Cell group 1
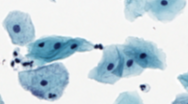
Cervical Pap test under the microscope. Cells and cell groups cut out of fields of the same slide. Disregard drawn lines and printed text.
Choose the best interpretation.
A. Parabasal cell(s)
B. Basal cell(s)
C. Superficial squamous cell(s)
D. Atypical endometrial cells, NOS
C. Superficial squamous cell(s)
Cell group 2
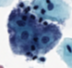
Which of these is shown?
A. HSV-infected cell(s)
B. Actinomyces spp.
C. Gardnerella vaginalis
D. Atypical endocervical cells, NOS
C. Gardnerella vaginalis